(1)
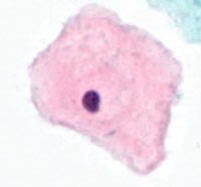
Cervical cytology, Papanicolaou stain.
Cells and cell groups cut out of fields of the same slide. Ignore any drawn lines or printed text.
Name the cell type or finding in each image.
Seen here: superficial squamous cell(s) (category: normal cellular component).
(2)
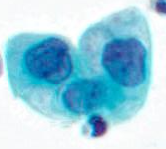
HSIL.
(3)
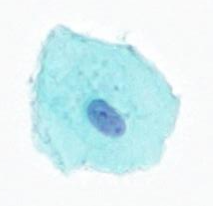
Intermediate squamous cell(s).
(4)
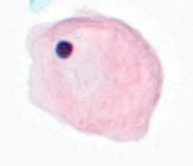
The finding here is superficial squamous cell(s).